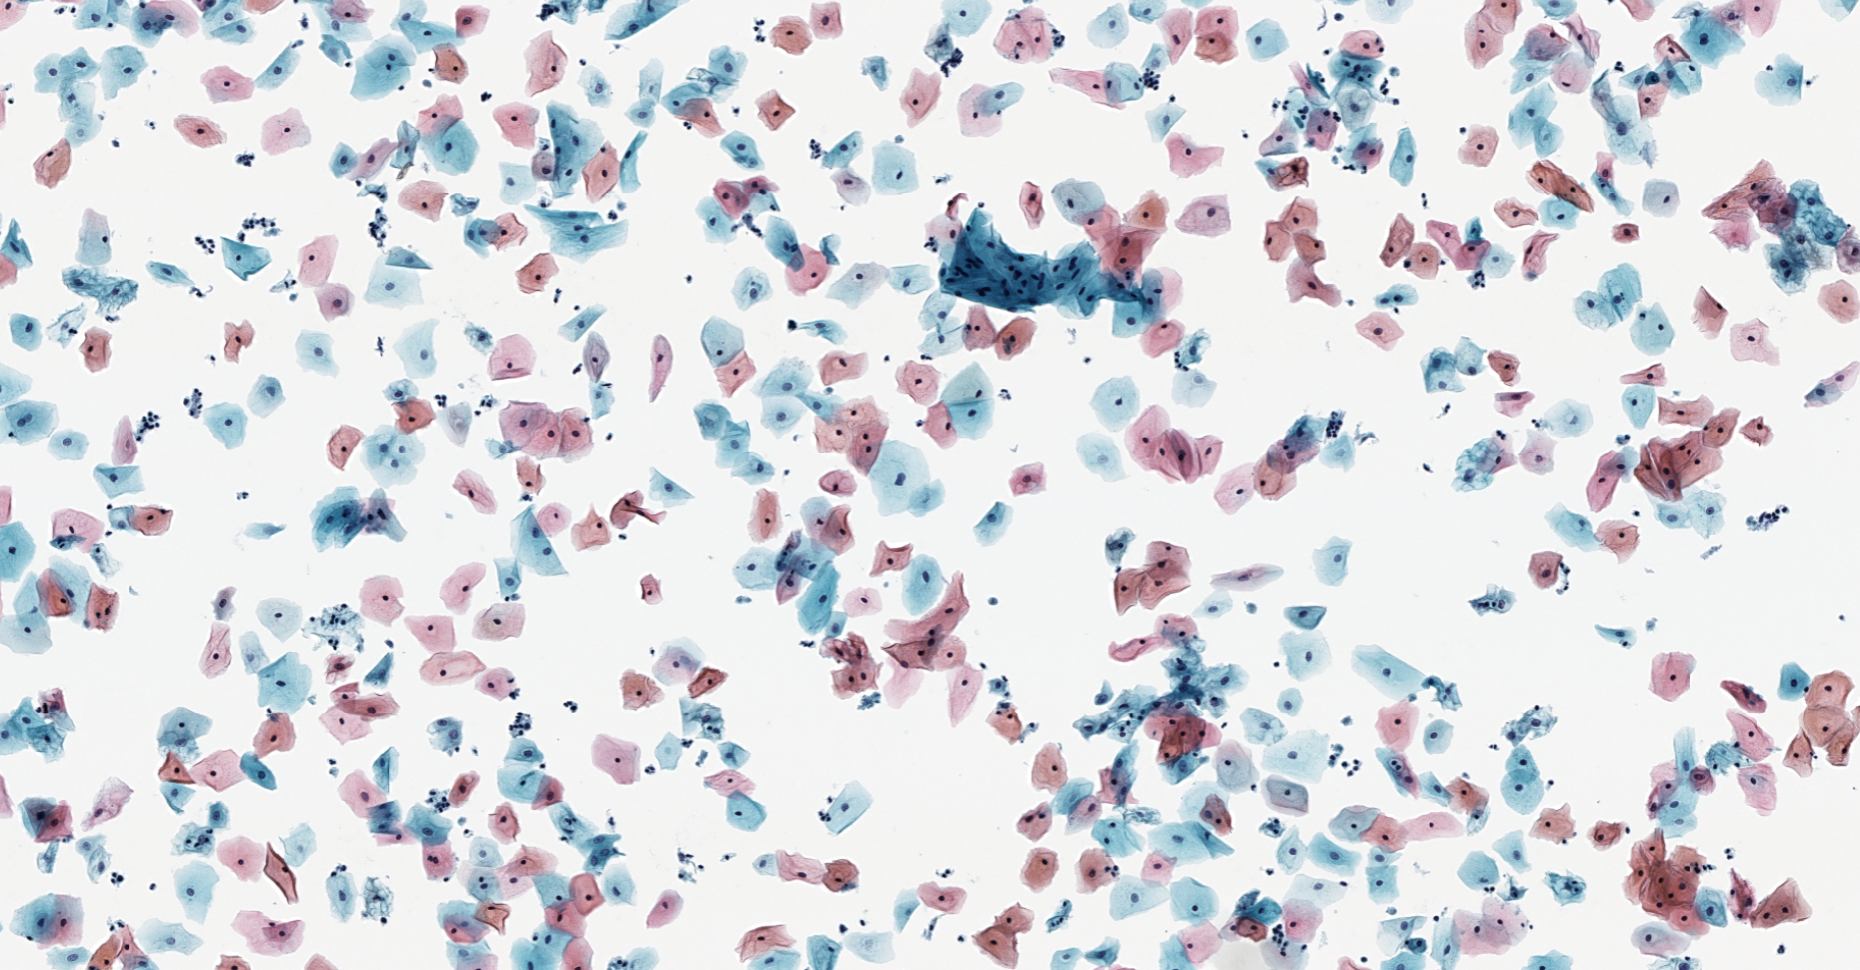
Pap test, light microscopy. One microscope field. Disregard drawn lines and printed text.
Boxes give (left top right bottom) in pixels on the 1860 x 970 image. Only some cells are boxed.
1. Intermediate squamous cell(s): (780 368 1075 577)